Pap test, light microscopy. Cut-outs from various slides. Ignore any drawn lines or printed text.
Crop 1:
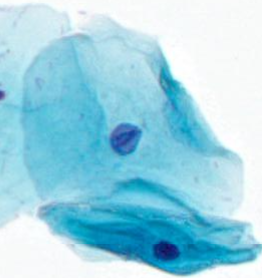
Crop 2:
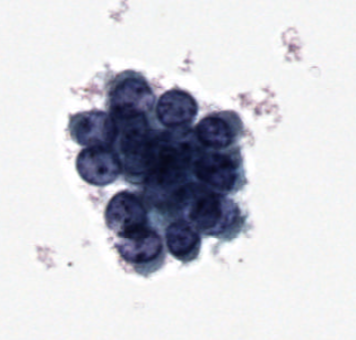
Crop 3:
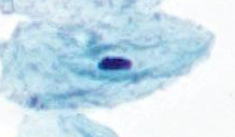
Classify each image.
Crop 1: intermediate squamous cell(s)
Crop 2: endometrial adenocarcinoma
Crop 3: superficial squamous cell(s)